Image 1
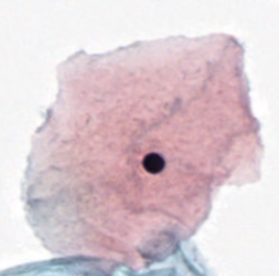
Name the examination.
Cervical cytology, Papanicolaou stain.
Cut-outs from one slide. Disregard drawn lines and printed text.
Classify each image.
The finding here is superficial squamous cell(s).
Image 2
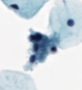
Interpretation: endocervical cell(s).
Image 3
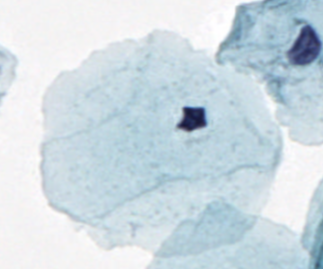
Read as superficial squamous cell(s).